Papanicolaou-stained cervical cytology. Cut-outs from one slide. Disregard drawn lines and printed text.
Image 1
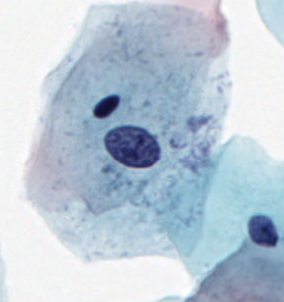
Intermediate squamous cell(s).
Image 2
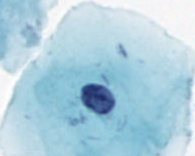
The finding here is intermediate squamous cell(s).
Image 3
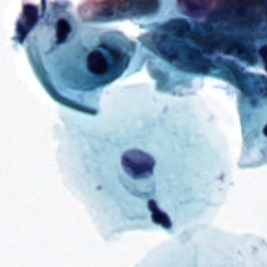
Intermediate squamous cell(s).
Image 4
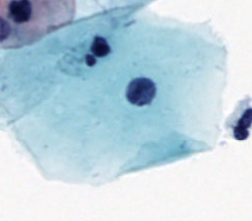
Interpretation: superficial squamous cell(s).
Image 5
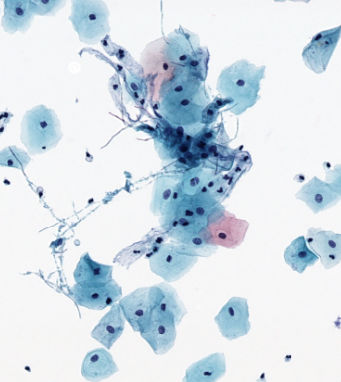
Seen here: Candida spp. (category: organism).
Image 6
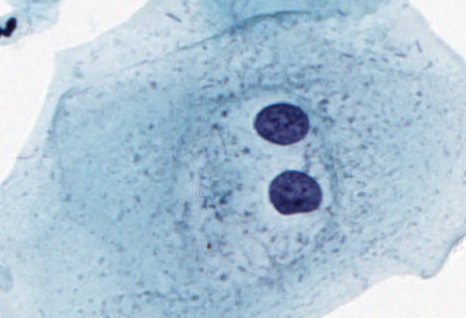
This shows intermediate squamous cell(s).
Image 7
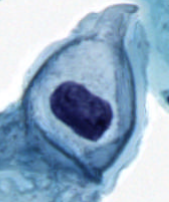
Read as squamous cell(s) with repair.
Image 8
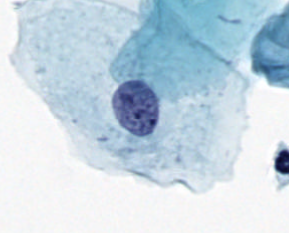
Read as intermediate squamous cell(s).